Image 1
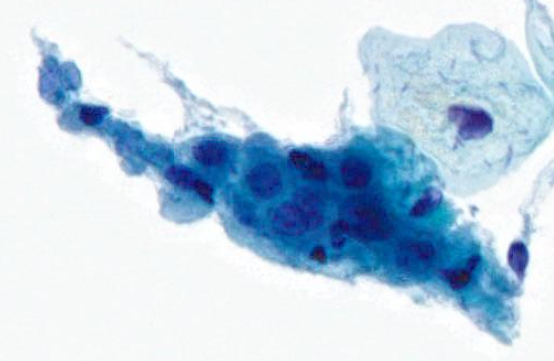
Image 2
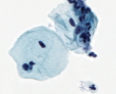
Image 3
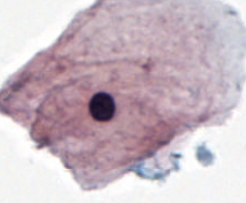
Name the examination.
Gynecologic cytology (Pap test).
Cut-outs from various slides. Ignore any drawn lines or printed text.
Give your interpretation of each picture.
Image 1: squamous metaplasia
Image 2: intermediate squamous cell(s)
Image 3: superficial squamous cell(s)